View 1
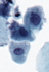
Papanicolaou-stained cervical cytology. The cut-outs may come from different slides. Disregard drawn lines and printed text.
Finding: atypical squamous cells, cannot exclude HSIL (ASC-H)
Category: epithelial cell abnormality, squamous
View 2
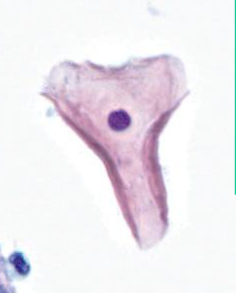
Finding: superficial squamous cell(s)
Category: normal cellular component